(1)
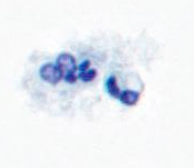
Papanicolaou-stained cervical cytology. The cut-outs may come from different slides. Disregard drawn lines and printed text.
Finding: polymorphonuclear neutrophil(s)
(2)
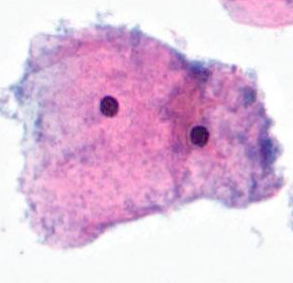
Finding: Gardnerella vaginalis (shift in flora suggestive of bacterial vaginosis)
Category: organism
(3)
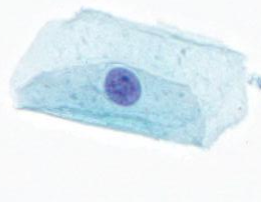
Finding: intermediate squamous cell(s)
Category: normal cellular component
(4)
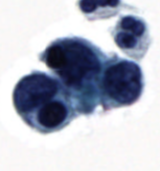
Finding: HSIL
Category: epithelial cell abnormality, squamous
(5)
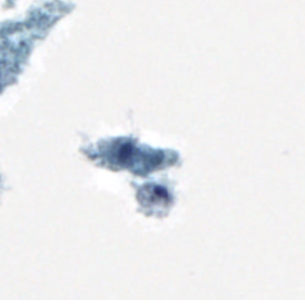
Finding: Trichomonas vaginalis
Category: organism
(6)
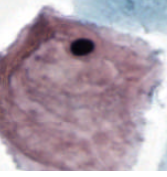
Finding: superficial squamous cell(s)
Category: normal cellular component
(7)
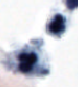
Finding: polymorphonuclear neutrophil(s)
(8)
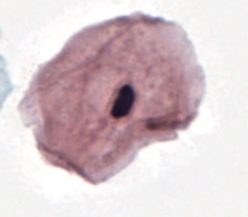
Finding: superficial squamous cell(s)
Category: normal cellular component